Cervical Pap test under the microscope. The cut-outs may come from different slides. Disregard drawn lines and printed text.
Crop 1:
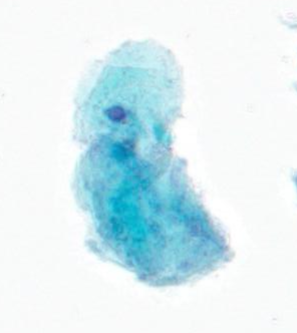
Seen here: Trichomonas vaginalis (category: organism).
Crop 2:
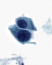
This shows squamous metaplasia.
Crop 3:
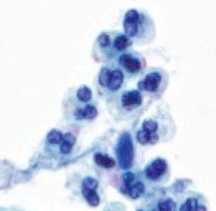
Interpretation: neutrophil(s).